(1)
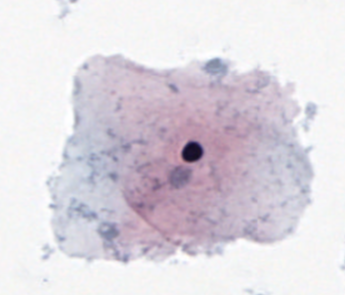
Cervical Pap test under the microscope.
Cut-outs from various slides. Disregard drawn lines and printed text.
Superficial squamous cell(s). Category: normal cellular component.
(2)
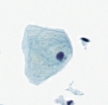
Seen here: intermediate squamous cell(s) (category: normal cellular component).
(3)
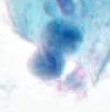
Trichomonas vaginalis.
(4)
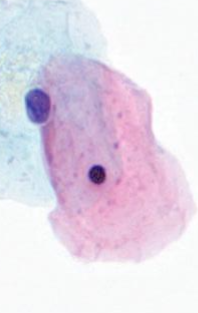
Interpretation: superficial squamous cell(s).